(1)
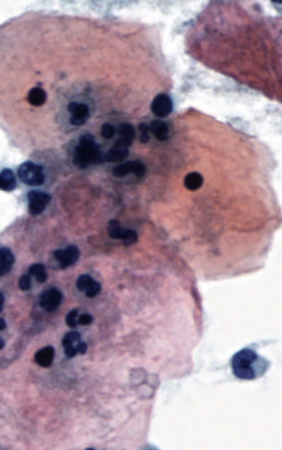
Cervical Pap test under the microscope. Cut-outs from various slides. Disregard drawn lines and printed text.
Read as superficial squamous cell(s).
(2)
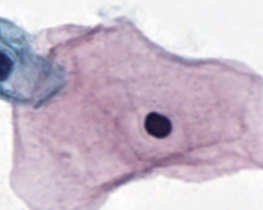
Interpretation: superficial squamous cell(s).
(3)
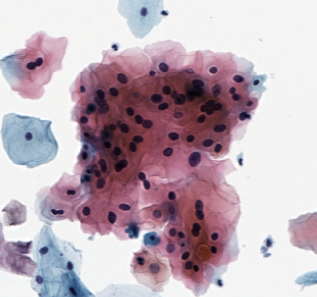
Atypical squamous cells of undetermined significance (ASC-US). Category: epithelial cell abnormality, squamous.
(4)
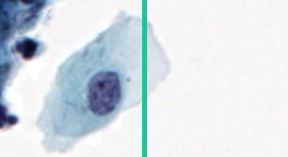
Read as intermediate squamous cell(s).
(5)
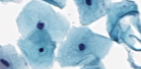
Intermediate squamous cell(s). Category: normal cellular component.